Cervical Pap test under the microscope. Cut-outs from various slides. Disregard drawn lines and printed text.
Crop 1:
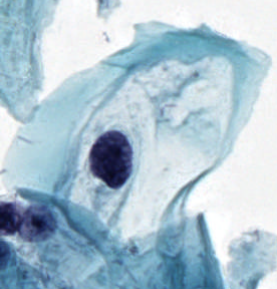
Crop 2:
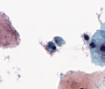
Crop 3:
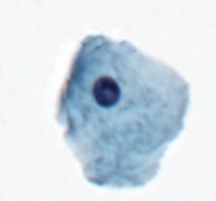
Crop 1: LSIL
Crop 2: Candida spp.
Crop 3: intermediate squamous cell(s)